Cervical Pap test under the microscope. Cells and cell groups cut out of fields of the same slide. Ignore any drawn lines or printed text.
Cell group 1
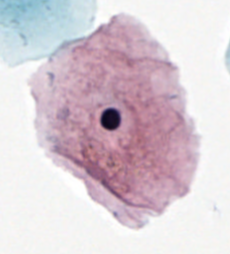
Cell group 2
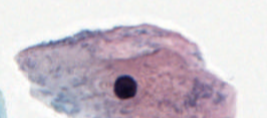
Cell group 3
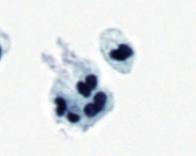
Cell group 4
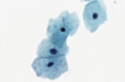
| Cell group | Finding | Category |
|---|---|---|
| 1 | superficial squamous cell(s) | normal cellular component |
| 2 | superficial squamous cell(s) | normal cellular component |
| 3 | polymorphonuclear neutrophil(s) | - |
| 4 | intermediate squamous cell(s) | normal cellular component |